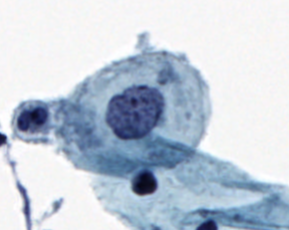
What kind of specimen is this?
Gynecologic cytology (Pap test).
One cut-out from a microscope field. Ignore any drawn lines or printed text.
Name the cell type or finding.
Seen here: atypical squamous cells of undetermined significance (ASC-US) (category: epithelial cell abnormality, squamous).